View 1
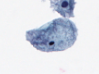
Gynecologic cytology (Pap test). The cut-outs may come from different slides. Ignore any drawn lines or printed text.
The finding here is shift in flora suggestive of bacterial vaginosis.
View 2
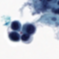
Seen here: atypical squamous cells, cannot exclude HSIL (ASC-H) (category: epithelial cell abnormality, squamous).
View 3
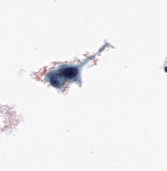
High-grade squamous intraepithelial lesion (HSIL).
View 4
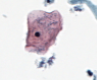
Superficial squamous cell(s). Category: normal cellular component.
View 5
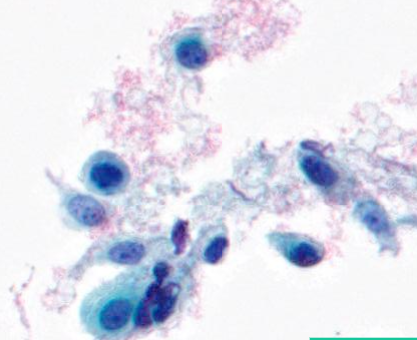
High-grade squamous intraepithelial lesion (HSIL). Category: epithelial cell abnormality, squamous.